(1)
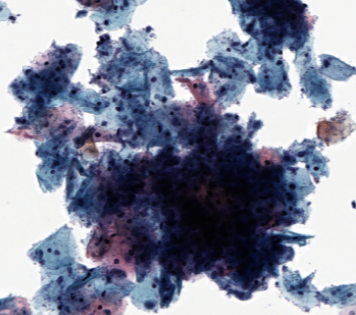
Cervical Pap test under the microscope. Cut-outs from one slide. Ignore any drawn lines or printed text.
The finding here is shift in flora suggestive of bacterial vaginosis.
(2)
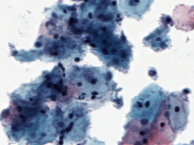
The finding here is shift in flora suggestive of bacterial vaginosis.
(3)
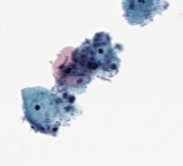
Seen here: shift in flora suggestive of bacterial vaginosis (category: organism).
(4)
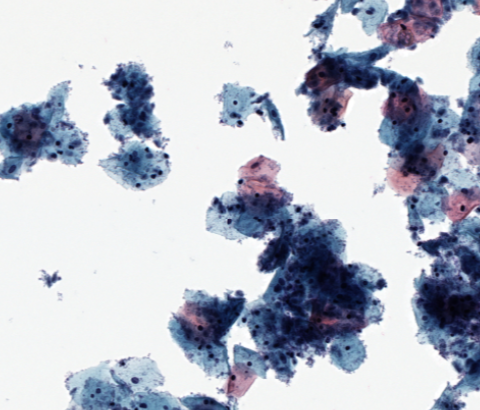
The finding here is shift in flora suggestive of bacterial vaginosis.
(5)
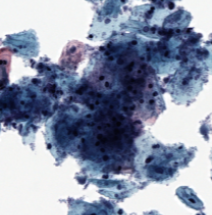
Read as shift in flora suggestive of bacterial vaginosis.